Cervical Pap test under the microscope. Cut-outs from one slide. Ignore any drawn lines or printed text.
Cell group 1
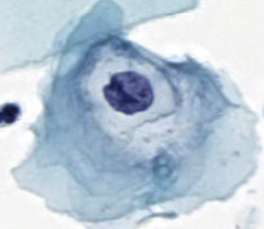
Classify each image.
ASC-US. Category: epithelial cell abnormality, squamous.
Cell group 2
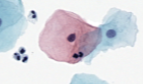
Interpretation: superficial squamous cell(s).
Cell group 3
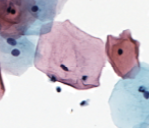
Superficial squamous cell(s).
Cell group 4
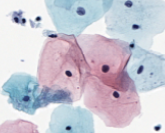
Superficial squamous cell(s). Category: normal cellular component.
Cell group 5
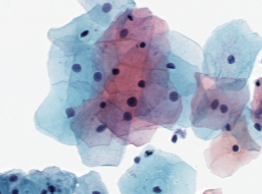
Intermediate squamous cell(s). Category: normal cellular component.
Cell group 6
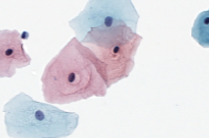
Interpretation: superficial squamous cell(s).
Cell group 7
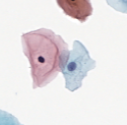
Superficial squamous cell(s).
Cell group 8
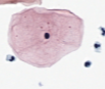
The finding here is superficial squamous cell(s).